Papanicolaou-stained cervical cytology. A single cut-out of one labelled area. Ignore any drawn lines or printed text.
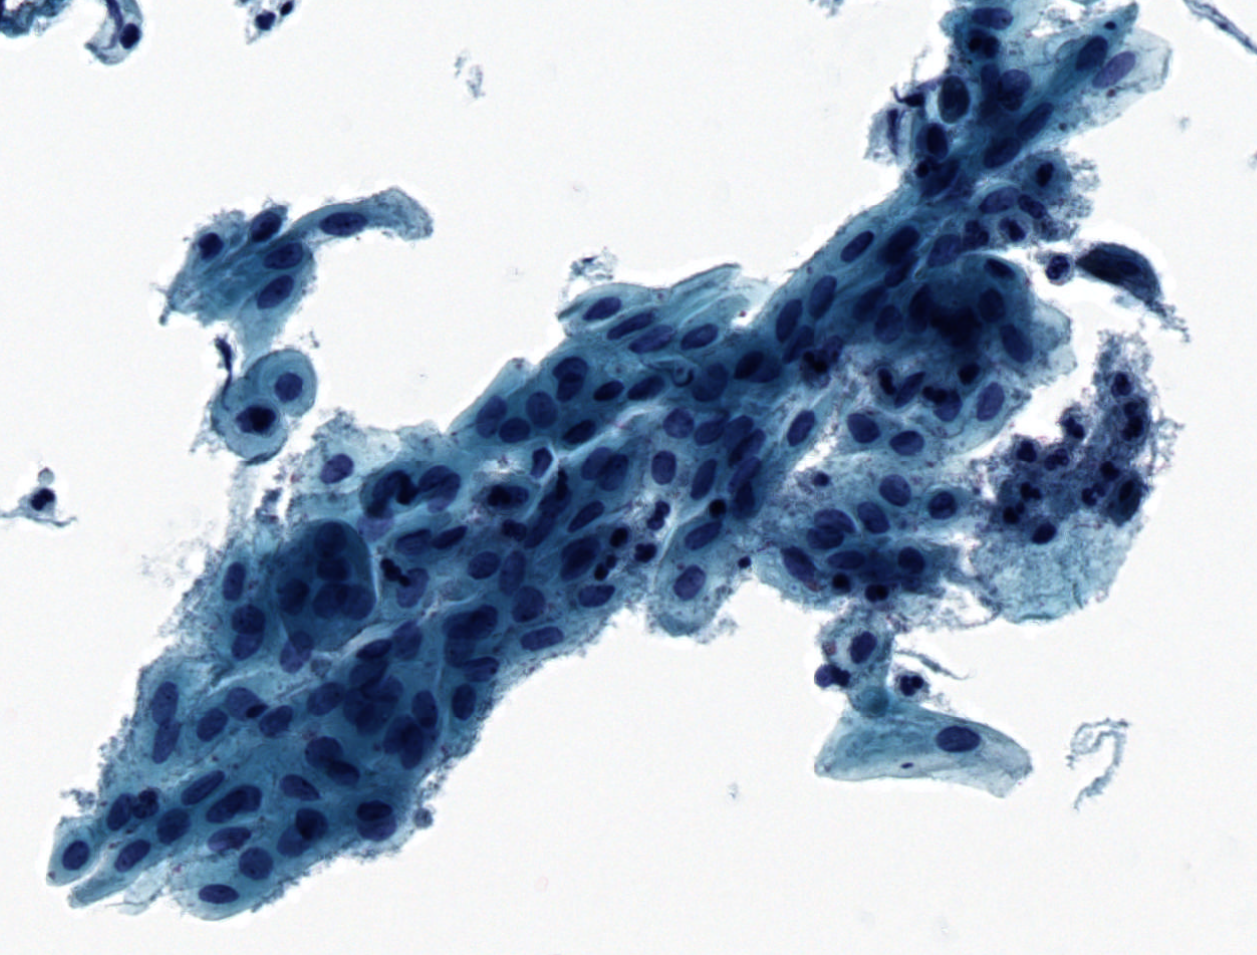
Read as parabasal cell(s).